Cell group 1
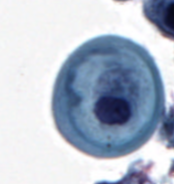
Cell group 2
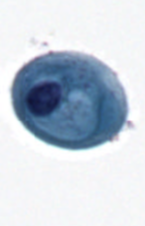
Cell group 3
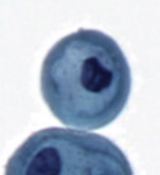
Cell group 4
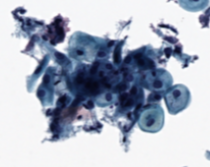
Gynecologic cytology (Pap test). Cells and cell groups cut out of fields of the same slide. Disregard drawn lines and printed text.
Cell group 1: atypical squamous cells of undetermined significance (ASC-US)
Cell group 2: squamous metaplasia
Cell group 3: atypical squamous cells of undetermined significance (ASC-US)
Cell group 4: squamous metaplasia